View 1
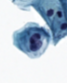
Gynecologic cytology (Pap test).
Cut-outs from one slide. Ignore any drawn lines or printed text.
LSIL.
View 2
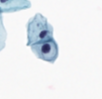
Read as atypical squamous cells of undetermined significance (ASC-US).
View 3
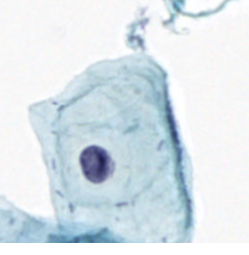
Read as intermediate squamous cell(s).
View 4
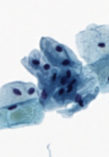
Read as intermediate squamous cell(s).